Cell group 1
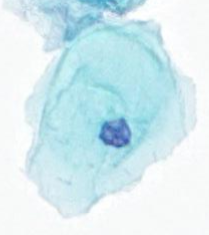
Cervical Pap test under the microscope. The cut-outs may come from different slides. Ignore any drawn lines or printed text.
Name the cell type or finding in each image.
Interpretation: intermediate squamous cell(s).
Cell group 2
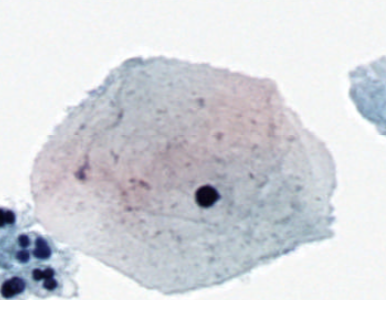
Superficial squamous cell(s).
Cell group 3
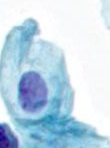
Squamous metaplasia. Category: non-neoplastic finding.
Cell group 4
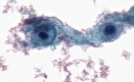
Interpretation: squamous metaplasia.
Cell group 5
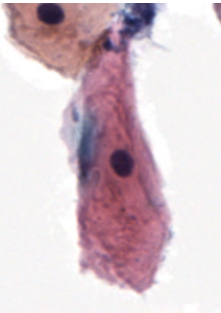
Superficial squamous cell(s).
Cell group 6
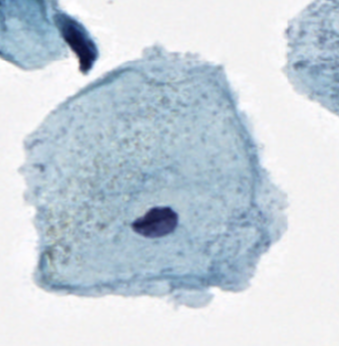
The finding here is intermediate squamous cell(s).